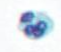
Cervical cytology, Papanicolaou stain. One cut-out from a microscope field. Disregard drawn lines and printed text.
Finding: neutrophil(s)